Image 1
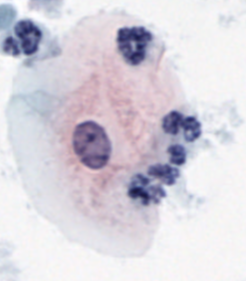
Papanicolaou-stained cervical cytology.
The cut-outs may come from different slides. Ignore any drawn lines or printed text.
Intermediate squamous cell(s). Category: normal cellular component.
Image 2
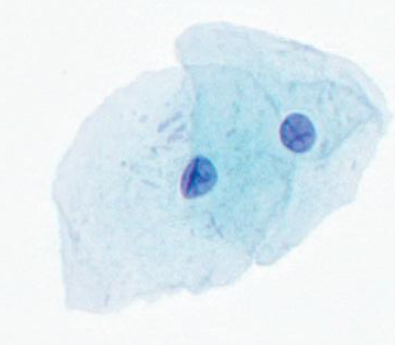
This shows intermediate squamous cell(s).